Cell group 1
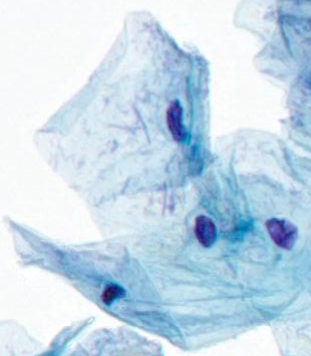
Cervical Pap test under the microscope.
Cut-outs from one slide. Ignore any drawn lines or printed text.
ASC-US. Category: epithelial cell abnormality, squamous.
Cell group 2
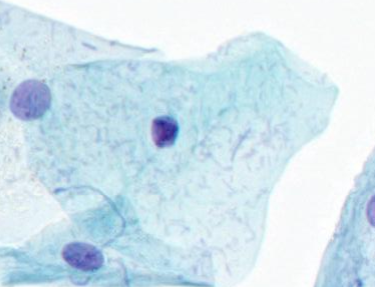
The finding here is ASC-US.
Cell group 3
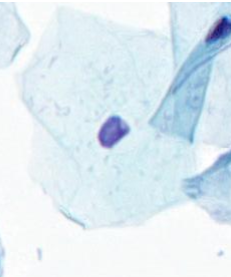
ASC-US.
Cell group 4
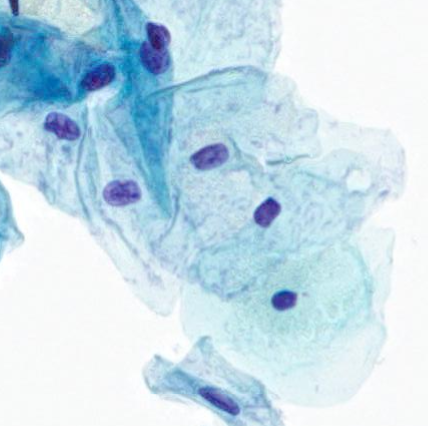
The finding here is ASC-US.
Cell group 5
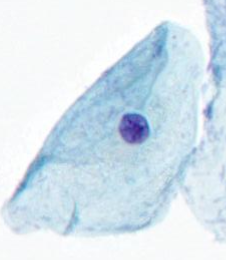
Seen here: ASC-US (category: epithelial cell abnormality, squamous).
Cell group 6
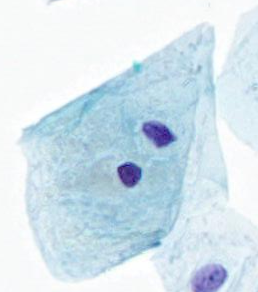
This shows ASC-US.